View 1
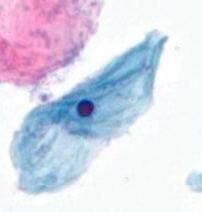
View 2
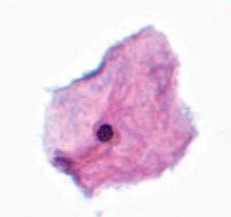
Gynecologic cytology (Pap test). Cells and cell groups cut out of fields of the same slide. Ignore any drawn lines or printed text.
View 1: superficial squamous cell(s)
View 2: superficial squamous cell(s)